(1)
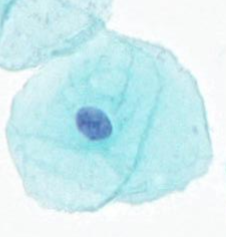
Cervical cytology, Papanicolaou stain.
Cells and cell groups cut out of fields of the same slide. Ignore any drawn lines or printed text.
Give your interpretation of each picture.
The finding here is intermediate squamous cell(s).
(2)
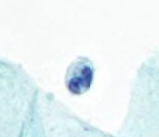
Read as neutrophil(s).
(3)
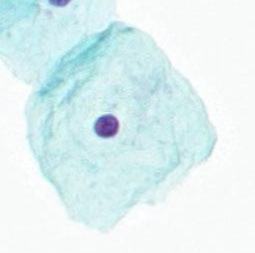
Superficial squamous cell(s).
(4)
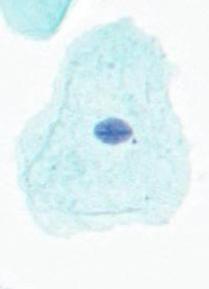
Intermediate squamous cell(s).
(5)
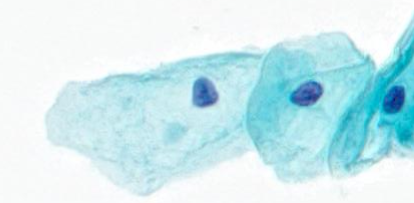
Intermediate squamous cell(s).